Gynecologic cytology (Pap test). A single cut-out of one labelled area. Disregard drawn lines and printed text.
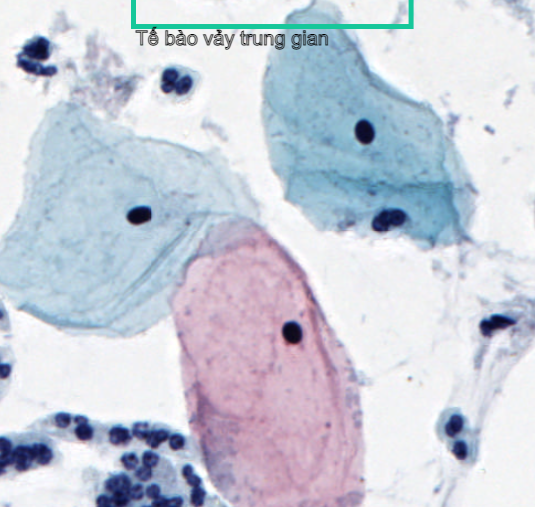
The finding here is superficial squamous cell(s).